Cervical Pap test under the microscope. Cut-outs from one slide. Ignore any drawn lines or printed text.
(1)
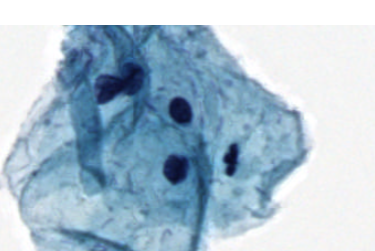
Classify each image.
The finding here is superficial squamous cell(s).
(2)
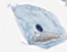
The finding here is intermediate squamous cell(s).
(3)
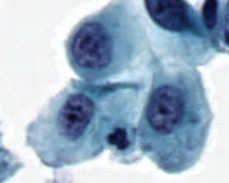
Read as parabasal cell(s).
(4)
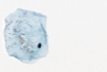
Superficial squamous cell(s). Category: normal cellular component.
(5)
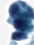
Interpretation: ASC-US.
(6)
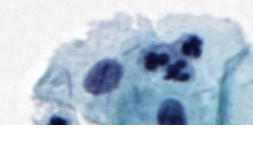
Read as intermediate squamous cell(s).